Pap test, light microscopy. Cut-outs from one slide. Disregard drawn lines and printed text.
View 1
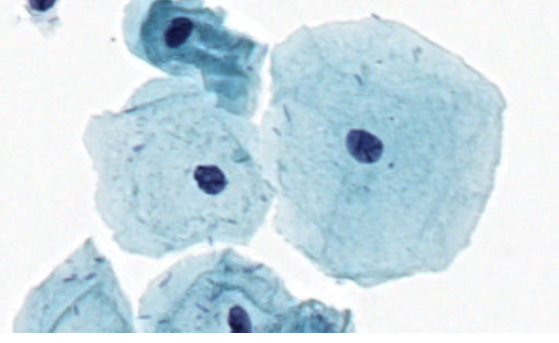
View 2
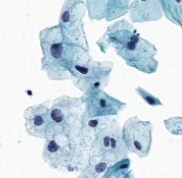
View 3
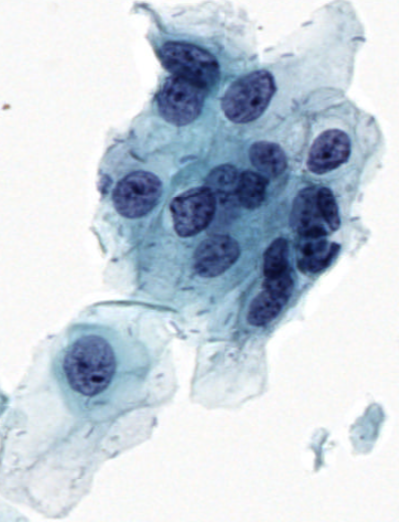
View 1: intermediate squamous cell(s)
View 2: atypical squamous cells of undetermined significance (ASC-US)
View 3: LSIL